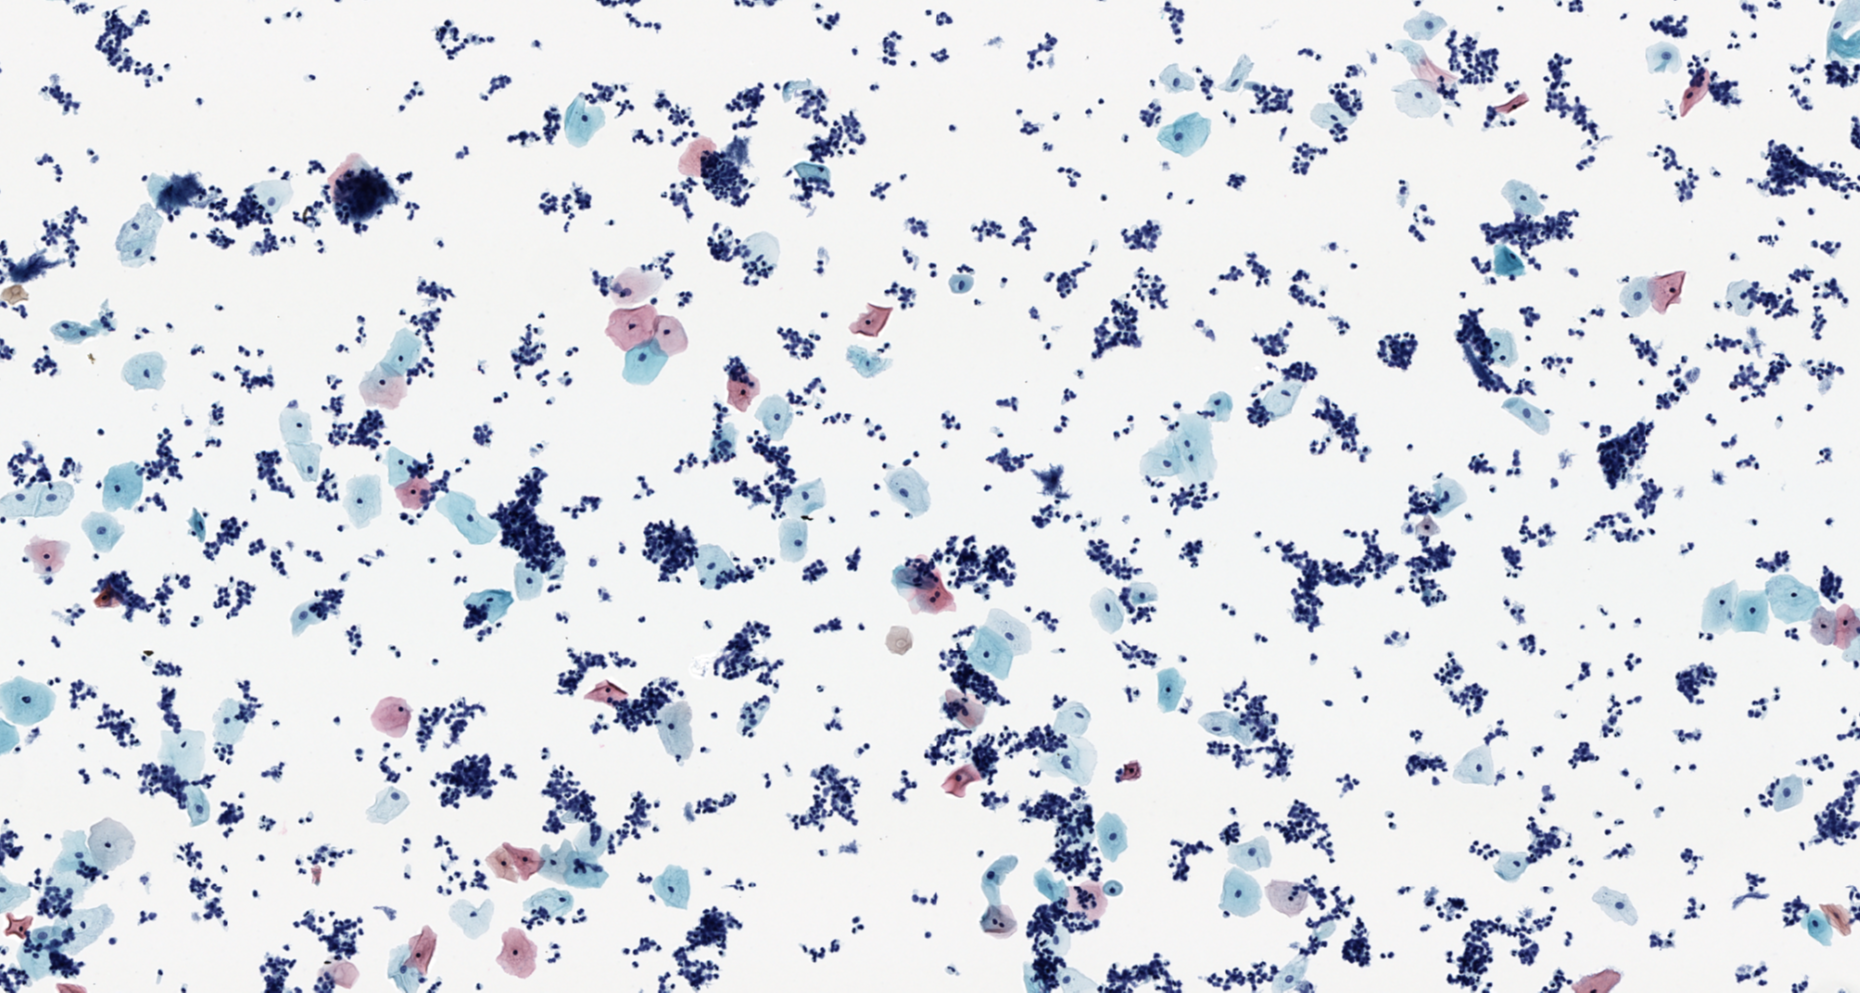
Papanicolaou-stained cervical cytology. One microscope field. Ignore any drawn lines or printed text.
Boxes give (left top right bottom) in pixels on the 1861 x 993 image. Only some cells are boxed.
- (194 504 260 589): polymorphonuclear neutrophil(s)
- (302 161 418 248): polymorphonuclear neutrophil(s)
- (708 616 800 673): polymorphonuclear neutrophil(s)
- (1066 291 1155 356): polymorphonuclear neutrophil(s)
- (1439 635 1491 718): polymorphonuclear neutrophil(s)